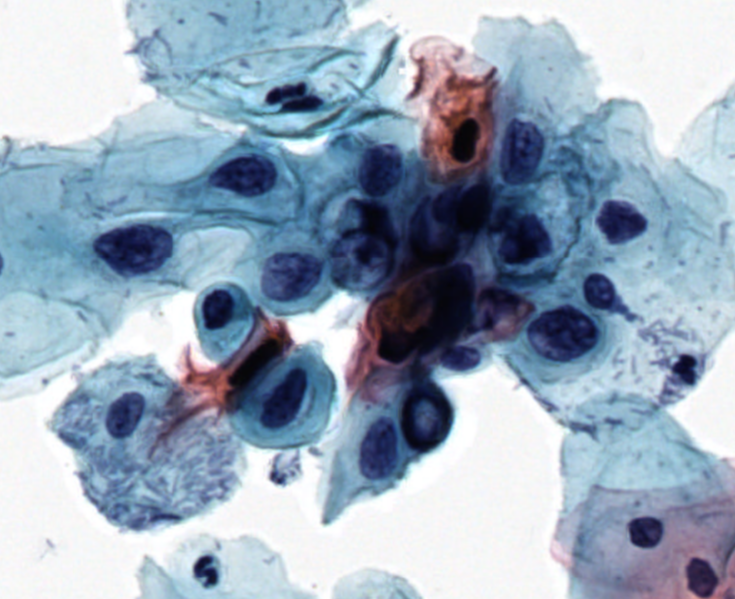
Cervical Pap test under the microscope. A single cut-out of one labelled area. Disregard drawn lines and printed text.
The finding here is LSIL.